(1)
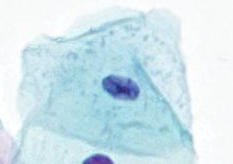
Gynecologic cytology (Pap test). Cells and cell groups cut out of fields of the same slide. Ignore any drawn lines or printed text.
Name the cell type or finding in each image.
This shows intermediate squamous cell(s).
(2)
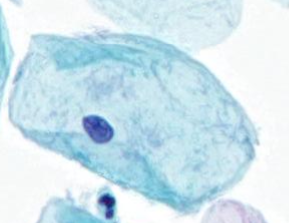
Seen here: intermediate squamous cell(s) (category: normal cellular component).